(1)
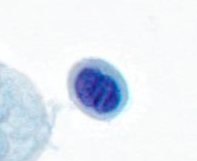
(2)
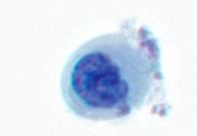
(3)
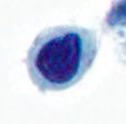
Gynecologic cytology (Pap test).
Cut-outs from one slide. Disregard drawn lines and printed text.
Image 1: HSIL
Image 2: HSIL
Image 3: HSIL